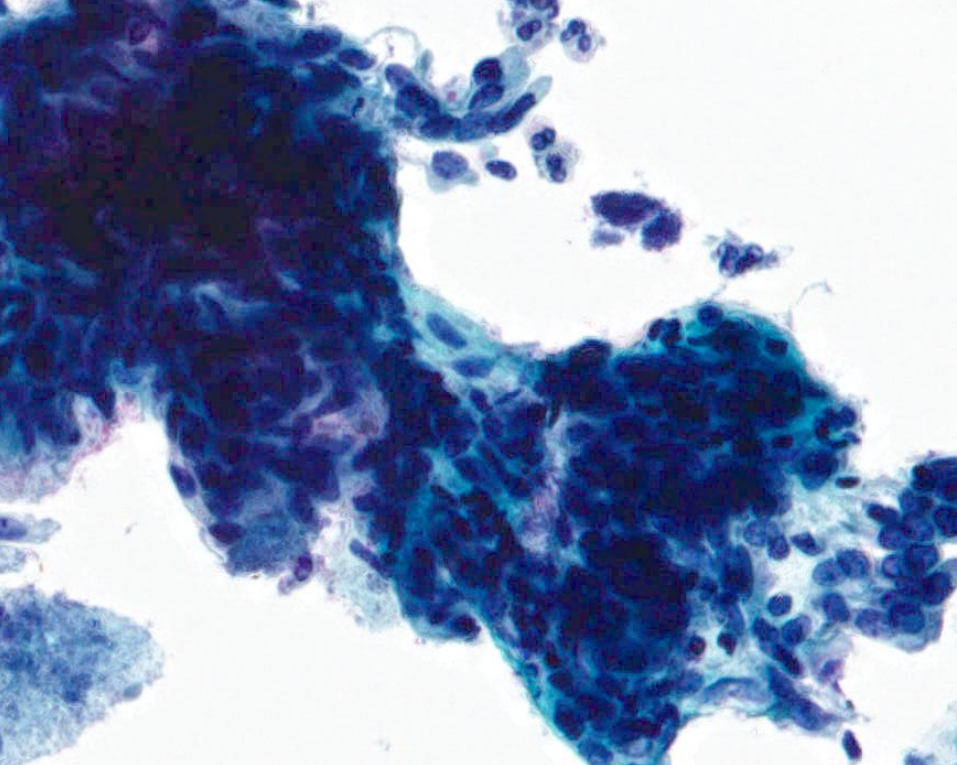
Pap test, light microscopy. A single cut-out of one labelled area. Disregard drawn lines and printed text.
The finding here is endocervical cell(s).